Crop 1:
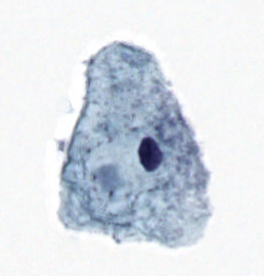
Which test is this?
Cervical Pap test under the microscope.
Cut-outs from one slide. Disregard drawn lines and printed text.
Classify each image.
Interpretation: superficial squamous cell(s).
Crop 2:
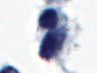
Read as HSIL.
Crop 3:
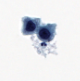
ASC-H. Category: epithelial cell abnormality, squamous.